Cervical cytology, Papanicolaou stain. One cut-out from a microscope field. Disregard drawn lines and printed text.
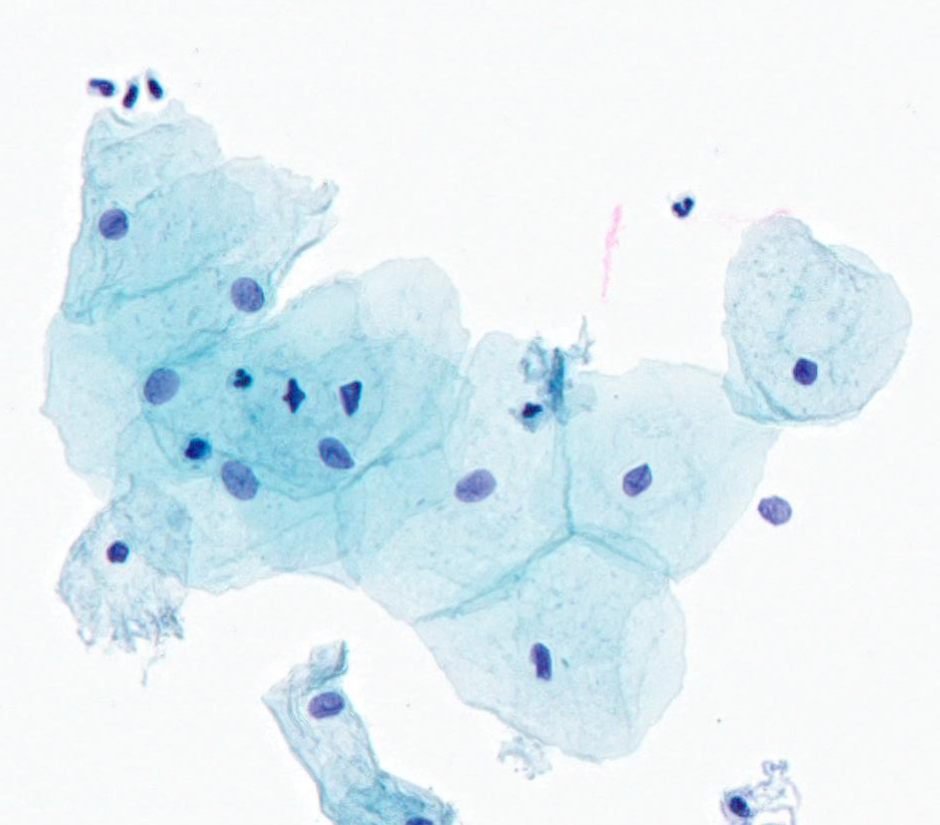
Intermediate squamous cell(s). Category: normal cellular component.